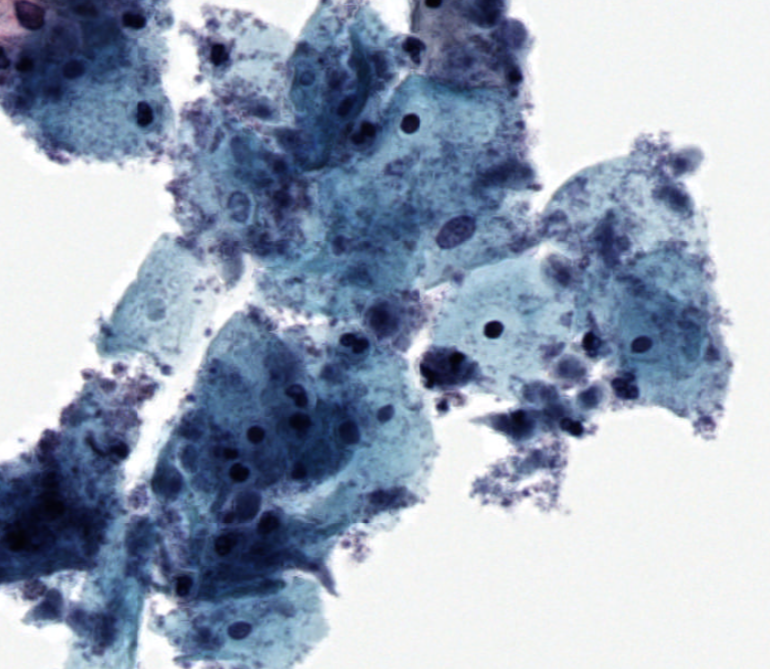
Papanicolaou-stained cervical cytology.
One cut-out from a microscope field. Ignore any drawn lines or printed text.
{"finding": "Gardnerella vaginalis", "category": "organism"}